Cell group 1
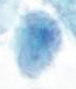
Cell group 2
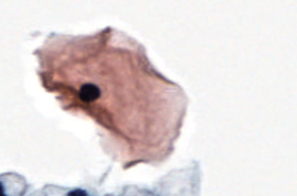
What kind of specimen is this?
Cervical Pap test under the microscope.
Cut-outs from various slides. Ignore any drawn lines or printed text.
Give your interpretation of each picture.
Cell group 1: Trichomonas vaginalis
Cell group 2: superficial squamous cell(s)